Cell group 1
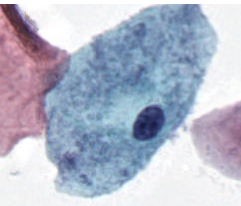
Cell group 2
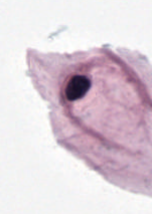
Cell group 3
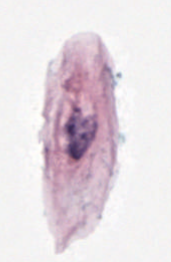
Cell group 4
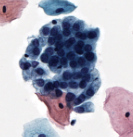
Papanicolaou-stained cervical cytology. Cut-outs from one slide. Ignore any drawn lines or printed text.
{"cell_group_1": "intermediate squamous cell(s)", "cell_group_2": "superficial squamous cell(s)", "cell_group_3": "superficial squamous cell(s)", "cell_group_4": "endocervical cell(s)"}